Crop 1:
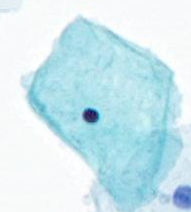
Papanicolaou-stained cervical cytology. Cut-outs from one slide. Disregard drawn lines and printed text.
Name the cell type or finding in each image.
Superficial squamous cell(s).
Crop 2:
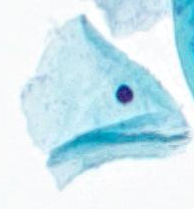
The finding here is superficial squamous cell(s).
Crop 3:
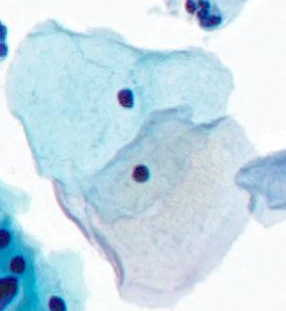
Seen here: superficial squamous cell(s) (category: normal cellular component).
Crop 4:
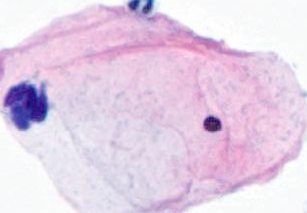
Interpretation: superficial squamous cell(s).